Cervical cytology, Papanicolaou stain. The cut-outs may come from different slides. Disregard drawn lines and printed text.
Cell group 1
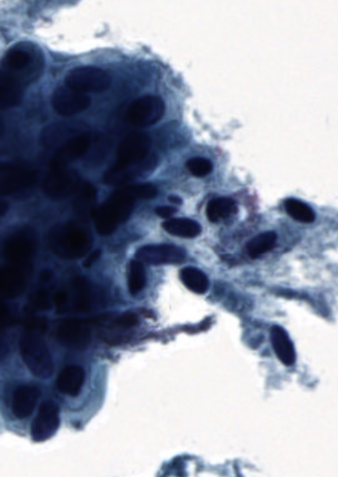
Finding: atypical squamous cells, cannot exclude HSIL (ASC-H)
Category: epithelial cell abnormality, squamous
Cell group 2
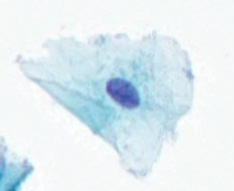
Finding: intermediate squamous cell(s)
Category: normal cellular component
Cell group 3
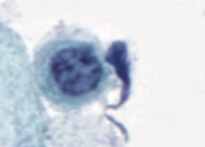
Finding: intermediate squamous cell(s)
Category: normal cellular component
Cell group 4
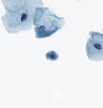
Finding: Trichomonas vaginalis
Category: organism
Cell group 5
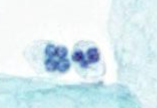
Finding: neutrophil(s)